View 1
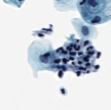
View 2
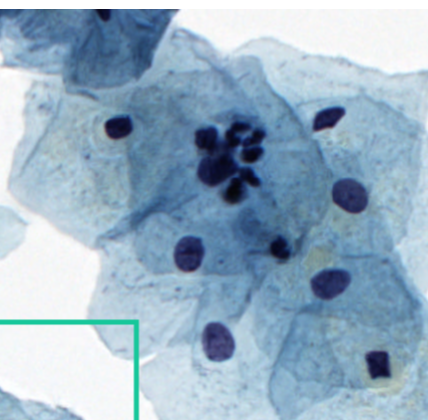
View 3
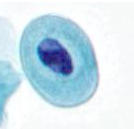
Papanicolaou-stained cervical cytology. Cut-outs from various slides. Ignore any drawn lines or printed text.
View 1: polymorphonuclear neutrophil(s)
View 2: intermediate squamous cell(s)
View 3: parabasal cell(s)